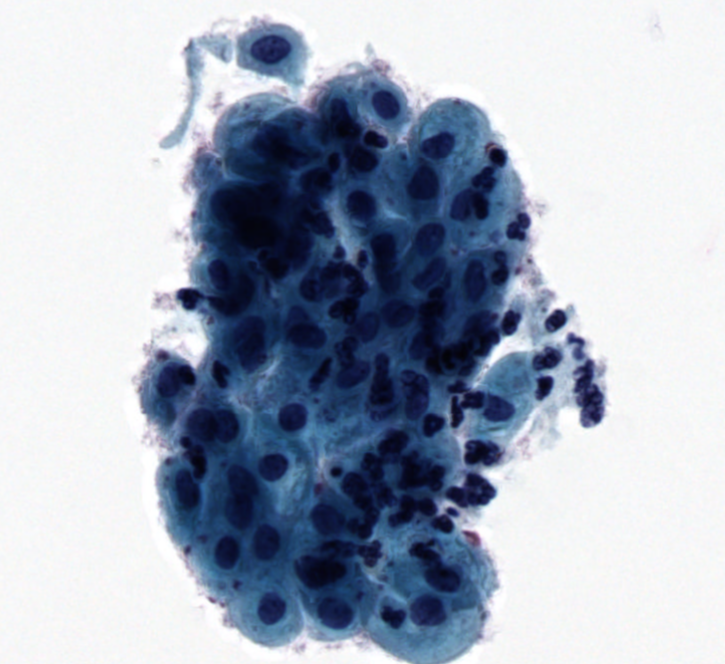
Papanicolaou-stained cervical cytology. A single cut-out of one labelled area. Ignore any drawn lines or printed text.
Parabasal cell(s). Category: normal cellular component.